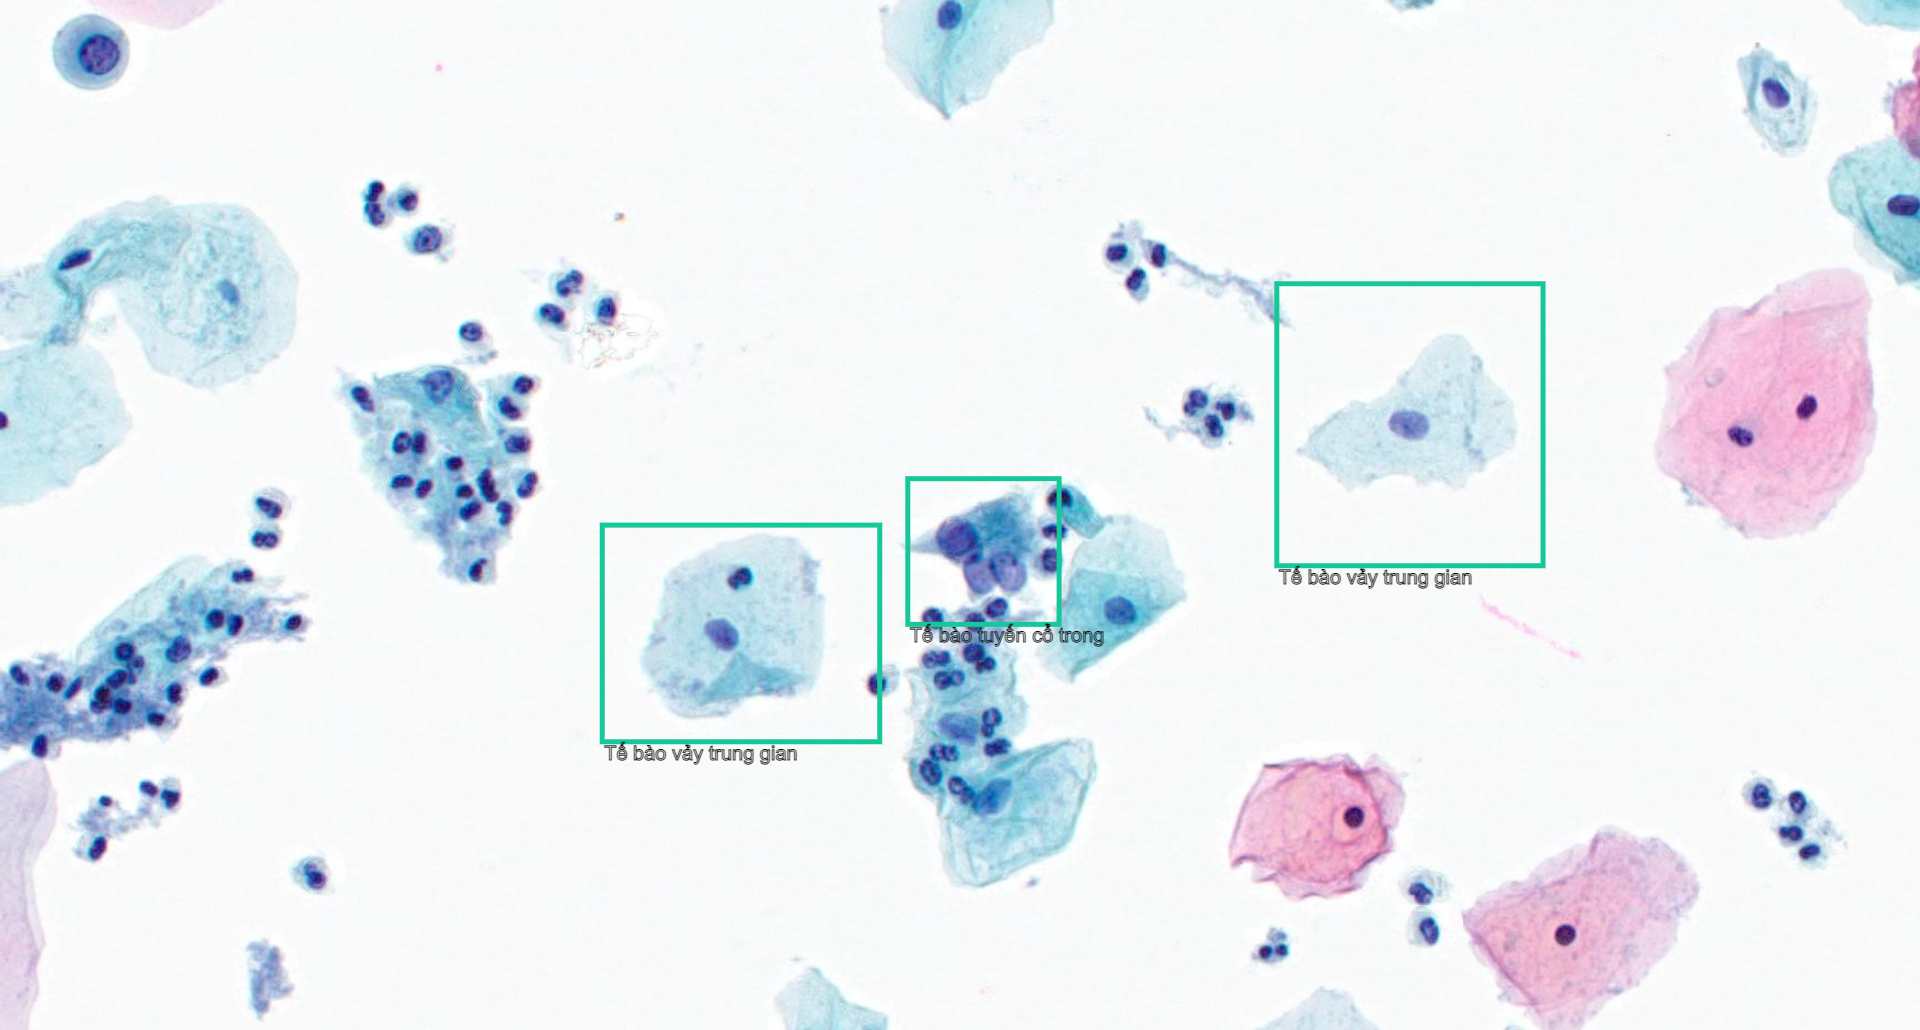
Cervical Pap test under the microscope.
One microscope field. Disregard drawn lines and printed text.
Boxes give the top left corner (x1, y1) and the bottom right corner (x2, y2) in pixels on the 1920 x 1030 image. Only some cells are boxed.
ASC-H at x1=4, y1=0, x2=183, y2=135
Intermediate squamous cell(s) at x1=602, y1=525, x2=880, y2=742
Endocervical glandular cell(s) at x1=908, y1=479, x2=1059, y2=624
Superficial squamous cell(s) at x1=1178, y1=701, x2=1419, y2=936
Intermediate squamous cell(s) at x1=1277, y1=284, x2=1543, y2=566
Superficial squamous cell(s) at x1=1629, y1=241, x2=1909, y2=568